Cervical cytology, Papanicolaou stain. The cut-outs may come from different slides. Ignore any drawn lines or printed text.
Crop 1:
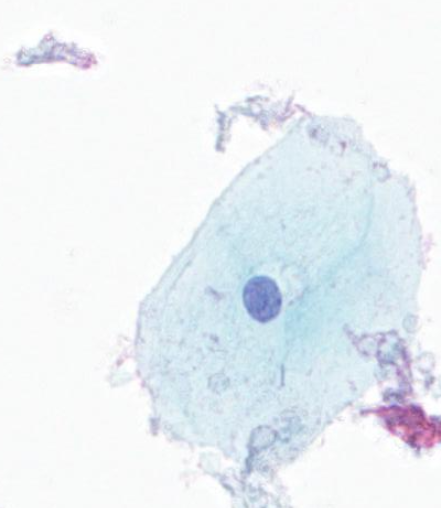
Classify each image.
Interpretation: intermediate squamous cell(s).
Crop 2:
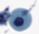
This shows parabasal cell(s).
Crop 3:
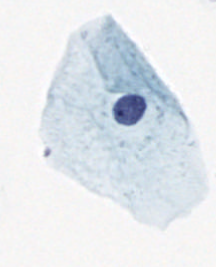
Seen here: intermediate squamous cell(s) (category: normal cellular component).
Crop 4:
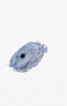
Read as Gardnerella vaginalis (shift in flora suggestive of bacterial vaginosis).